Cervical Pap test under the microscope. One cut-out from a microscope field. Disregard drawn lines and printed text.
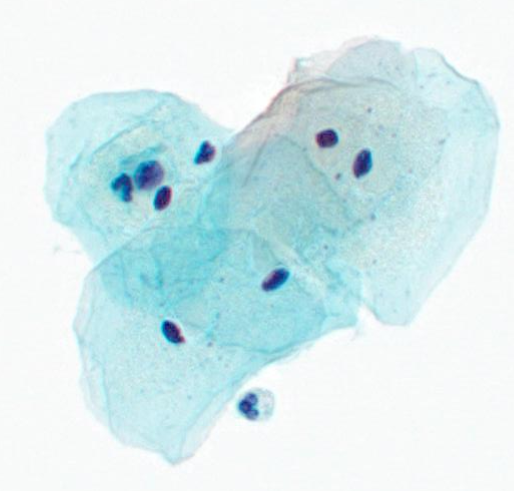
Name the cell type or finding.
Superficial squamous cell(s). Category: normal cellular component.